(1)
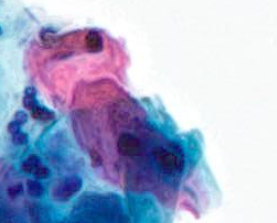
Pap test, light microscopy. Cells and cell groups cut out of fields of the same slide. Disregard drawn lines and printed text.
Finding: superficial squamous cell(s)
Category: normal cellular component
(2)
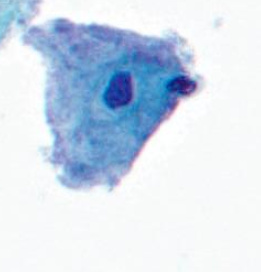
Finding: shift in flora suggestive of bacterial vaginosis
Category: organism
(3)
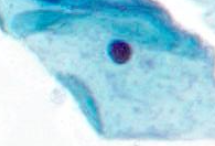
Finding: superficial squamous cell(s)
Category: normal cellular component
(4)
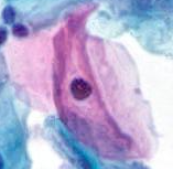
Finding: superficial squamous cell(s)
Category: normal cellular component